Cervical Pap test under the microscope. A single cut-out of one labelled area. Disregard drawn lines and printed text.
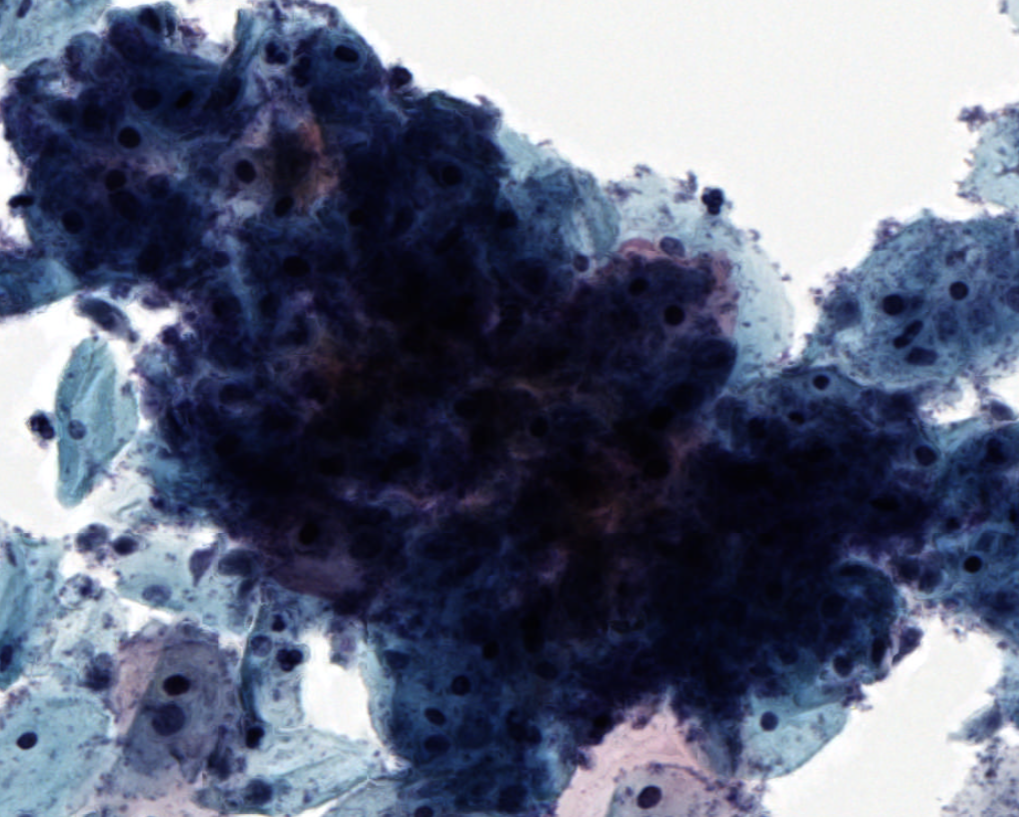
Finding: Gardnerella vaginalis
Category: organism